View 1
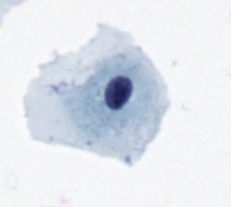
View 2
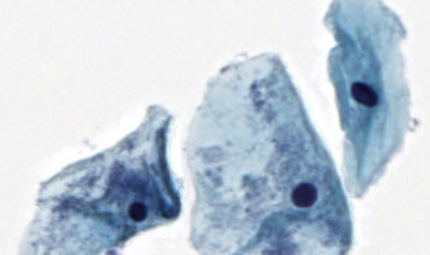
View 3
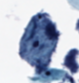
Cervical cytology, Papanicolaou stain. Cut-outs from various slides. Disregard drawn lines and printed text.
View 1: superficial squamous cell(s)
View 2: intermediate squamous cell(s)
View 3: shift in flora suggestive of bacterial vaginosis